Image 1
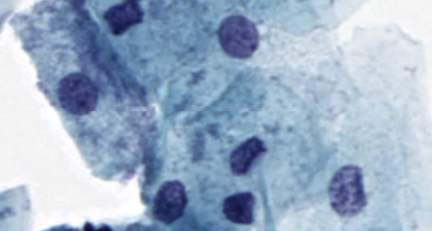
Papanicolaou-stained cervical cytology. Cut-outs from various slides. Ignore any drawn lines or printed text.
Intermediate squamous cell(s). Category: normal cellular component.
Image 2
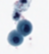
Basal cell(s).
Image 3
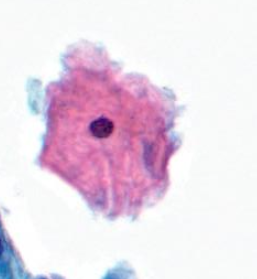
Read as superficial squamous cell(s).
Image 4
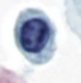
High-grade squamous intraepithelial lesion (HSIL). Category: epithelial cell abnormality, squamous.
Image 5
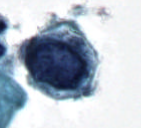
Seen here: cellular changes consistent with herpes simplex virus (category: organism).
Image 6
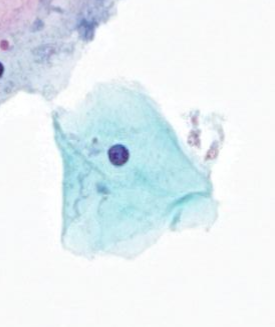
Seen here: superficial squamous cell(s) (category: normal cellular component).